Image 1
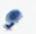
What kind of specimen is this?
Pap test, light microscopy.
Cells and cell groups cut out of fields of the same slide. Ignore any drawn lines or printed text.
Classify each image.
Squamous metaplasia. Category: non-neoplastic finding.
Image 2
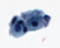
Squamous metaplasia. Category: non-neoplastic finding.
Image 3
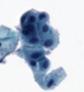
Interpretation: squamous metaplasia.
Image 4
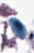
Squamous metaplasia.
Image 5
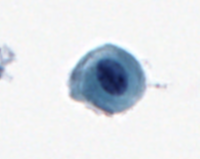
Squamous metaplasia. Category: non-neoplastic finding.
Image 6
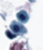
Read as squamous metaplasia.
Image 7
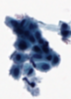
This shows squamous metaplasia.
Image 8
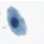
Squamous metaplasia.